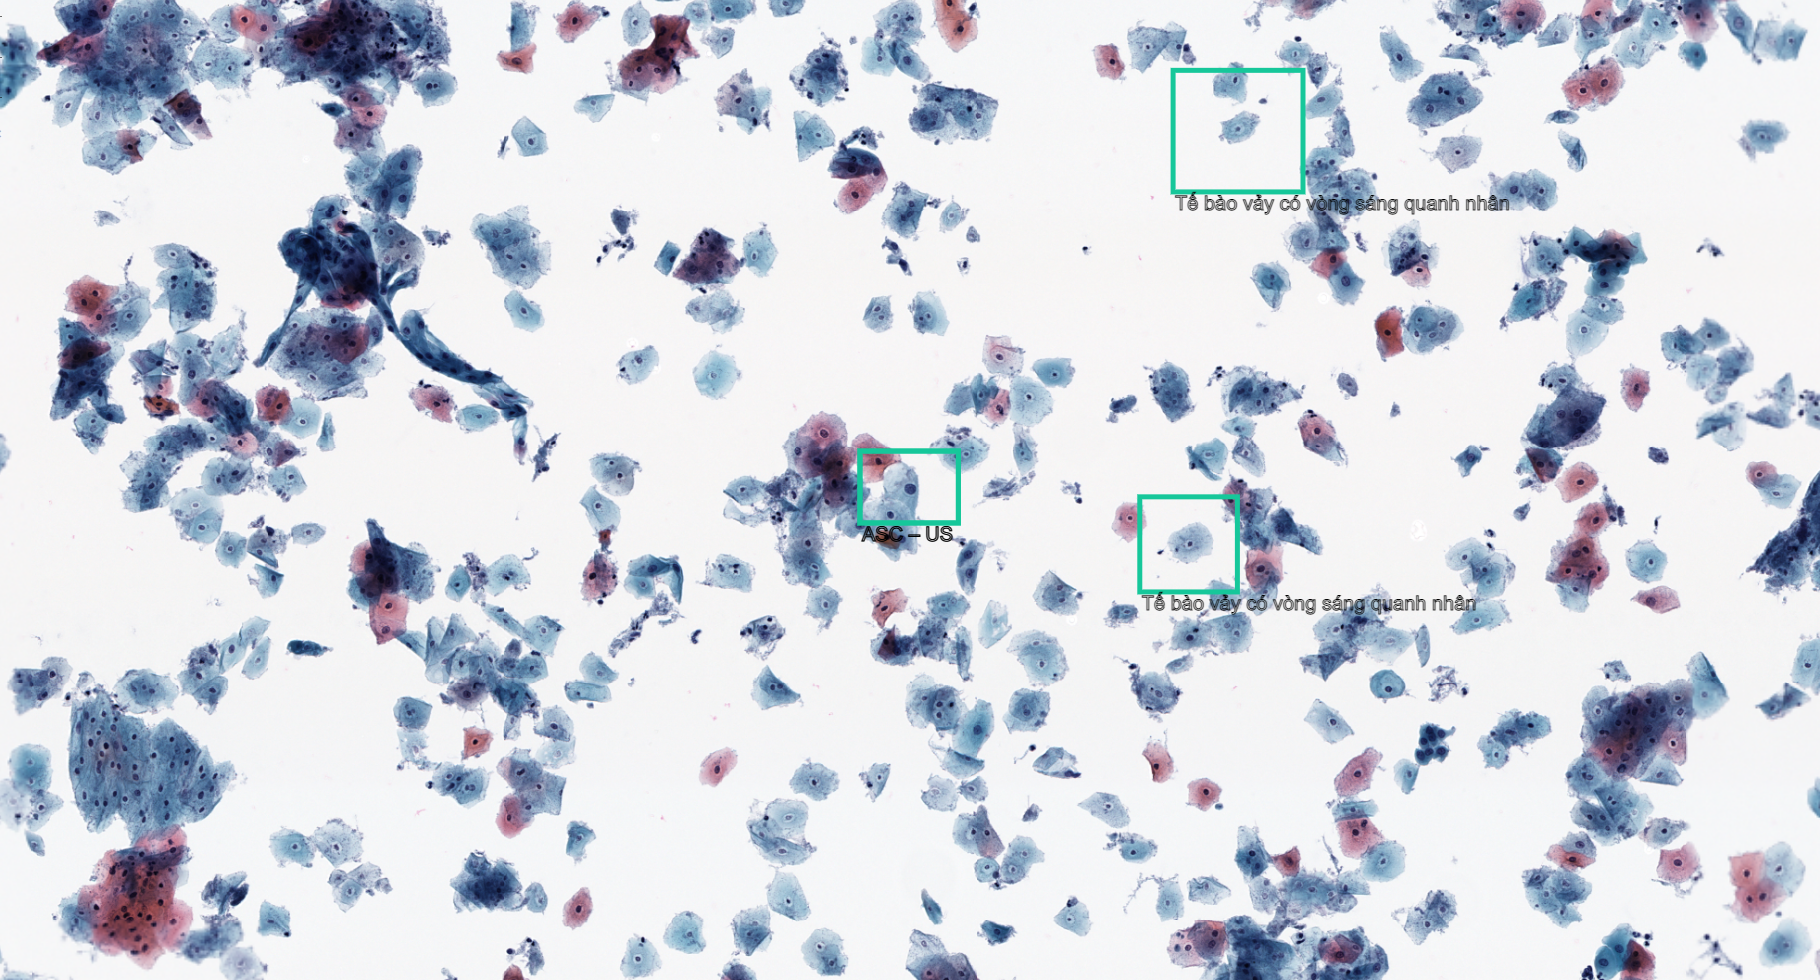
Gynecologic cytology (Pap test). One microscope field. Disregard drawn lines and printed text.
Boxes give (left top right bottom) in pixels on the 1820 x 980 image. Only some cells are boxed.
1. Squamous cell(s) with a perinuclear halo: (463 82 592 199)
2. Squamous cell(s) with a perinuclear halo: (737 855 838 943)
3. Squamous cell(s) with a perinuclear halo: (773 560 875 653)
4. ASC-US: (860 451 958 523)
5. Squamous cell(s) with a perinuclear halo: (1140 497 1237 592)
6. Squamous cell(s) with a perinuclear halo: (1173 70 1303 192)